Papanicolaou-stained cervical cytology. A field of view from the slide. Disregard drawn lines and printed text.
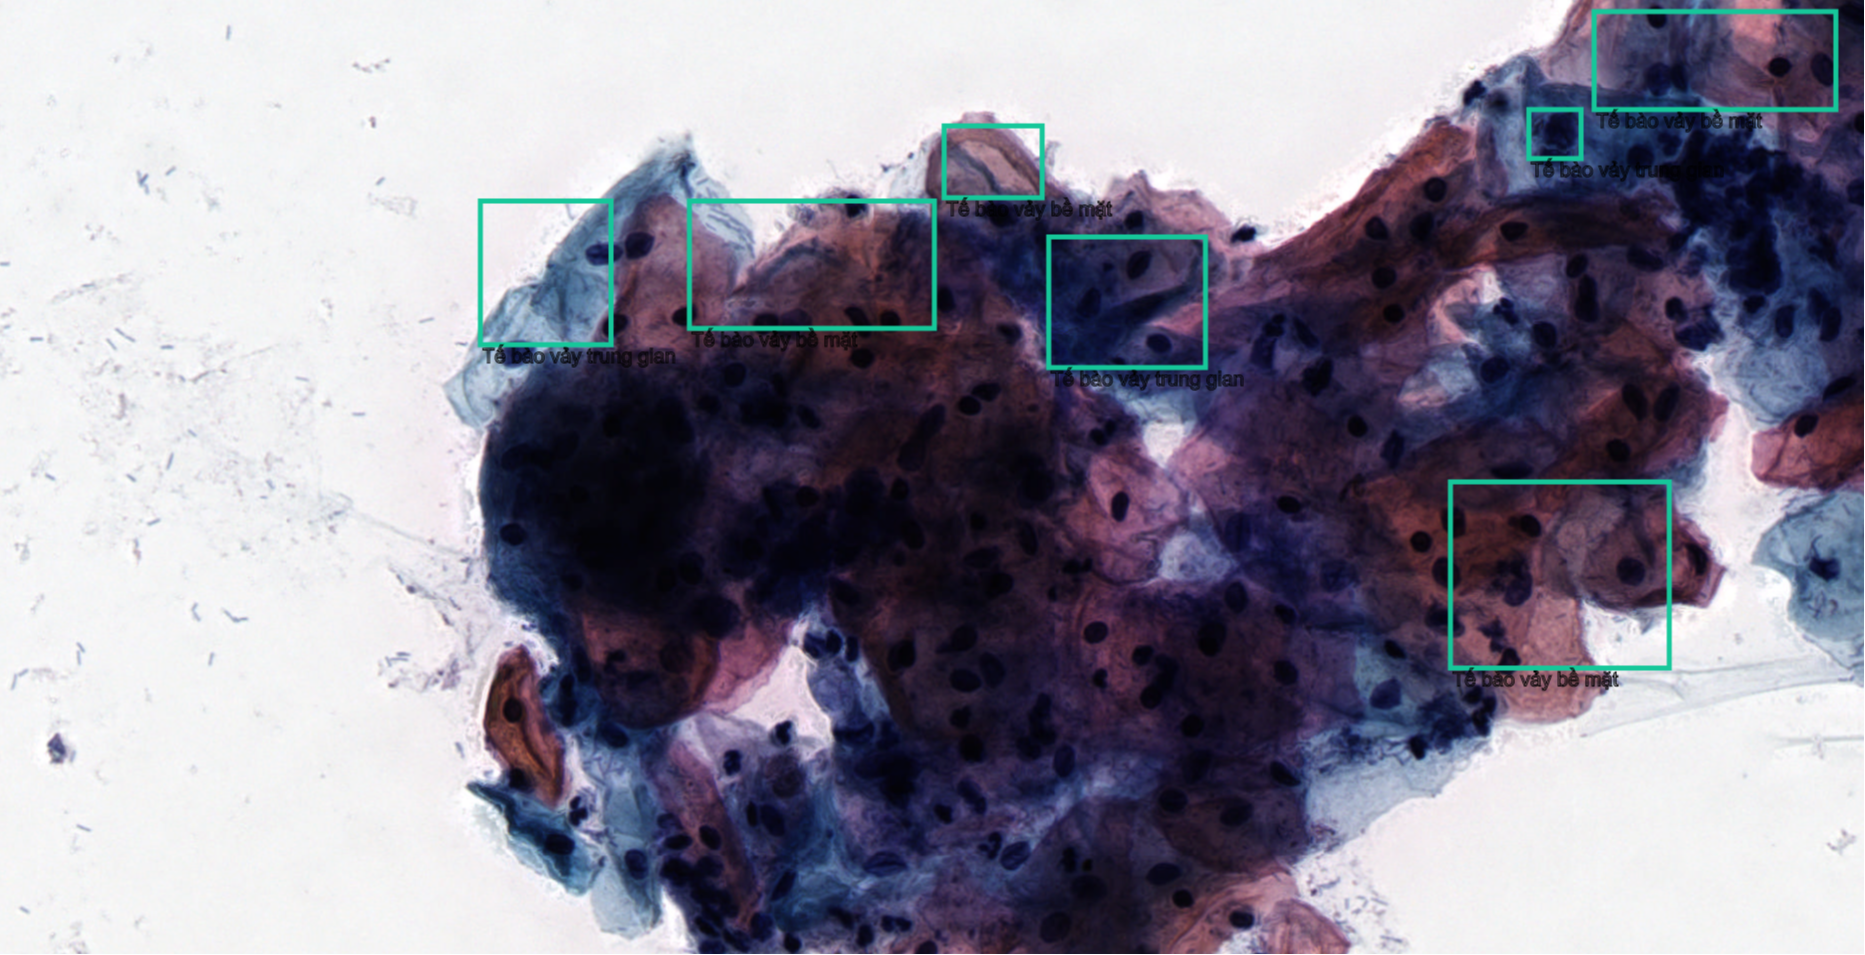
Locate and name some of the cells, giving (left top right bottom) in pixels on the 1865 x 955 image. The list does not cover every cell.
1. Superficial squamous cell(s): (456 623 585 823)
2. Superficial squamous cell(s): (1558 483 1755 656)